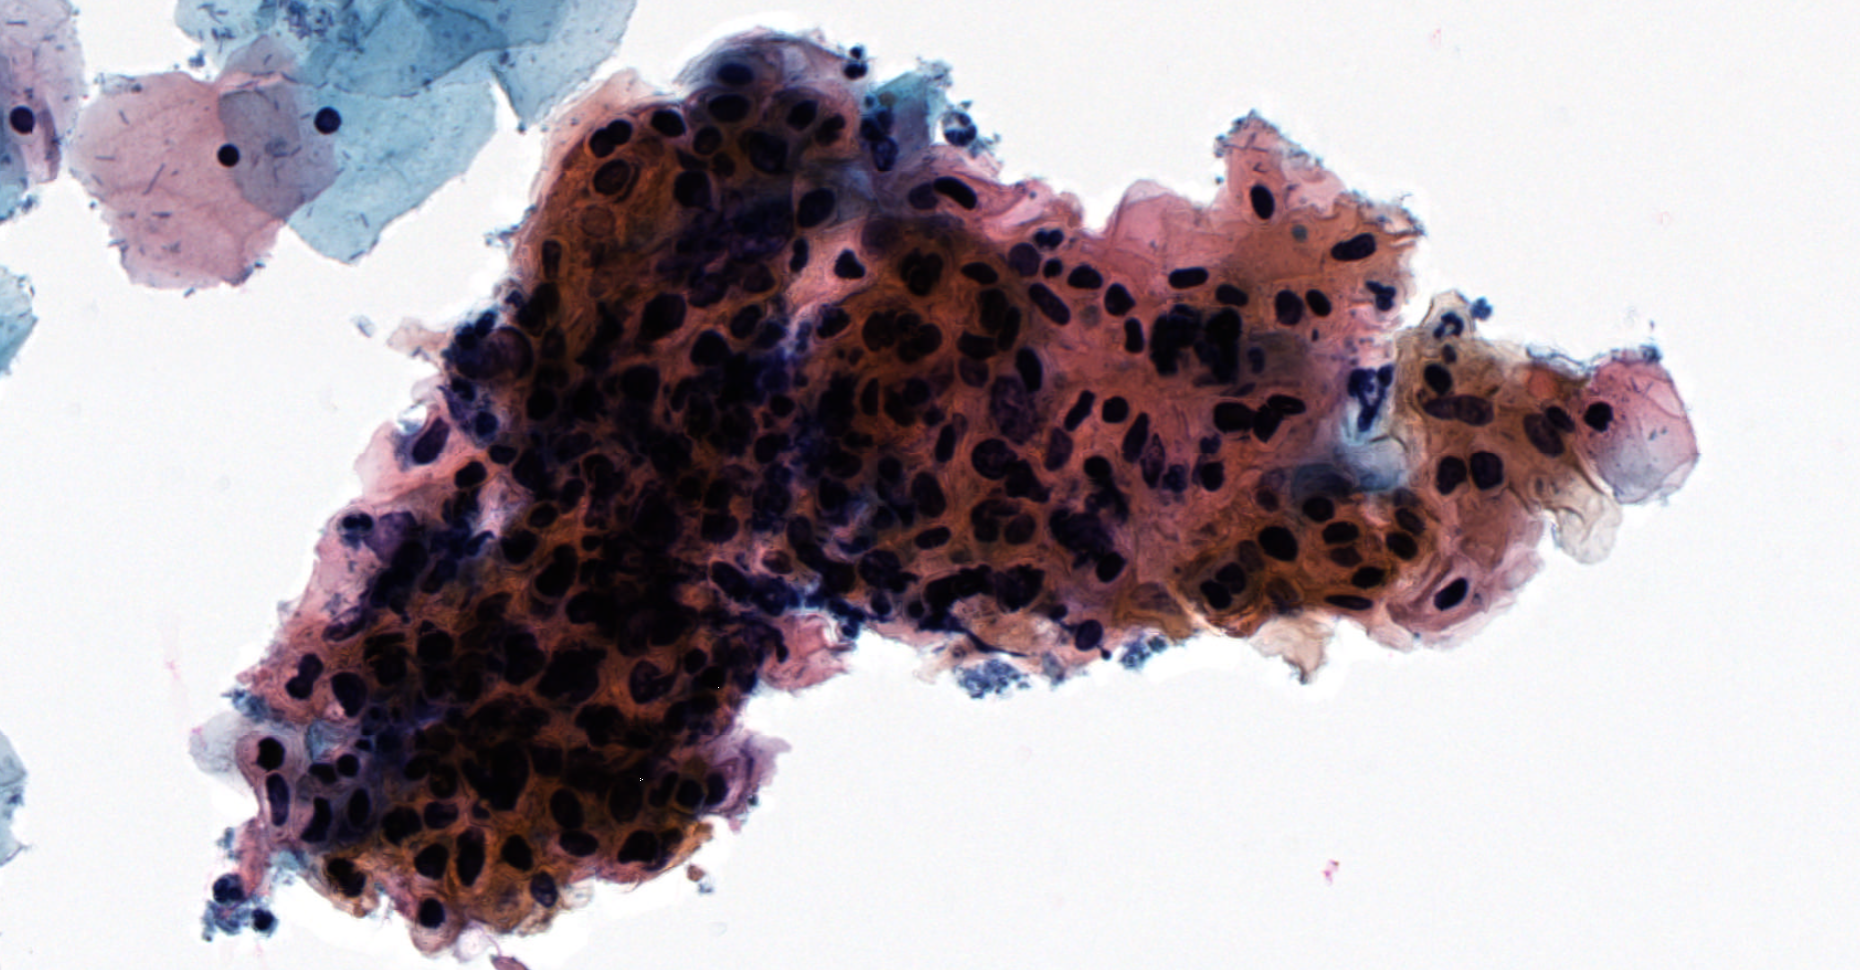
Pap test, light microscopy.
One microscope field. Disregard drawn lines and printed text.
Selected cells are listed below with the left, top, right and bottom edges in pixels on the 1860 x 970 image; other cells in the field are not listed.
- left=13, top=1, right=343, bottom=309: superficial squamous cell(s)